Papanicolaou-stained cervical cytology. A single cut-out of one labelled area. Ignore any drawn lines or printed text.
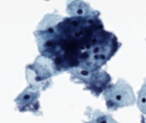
This shows Gardnerella vaginalis.